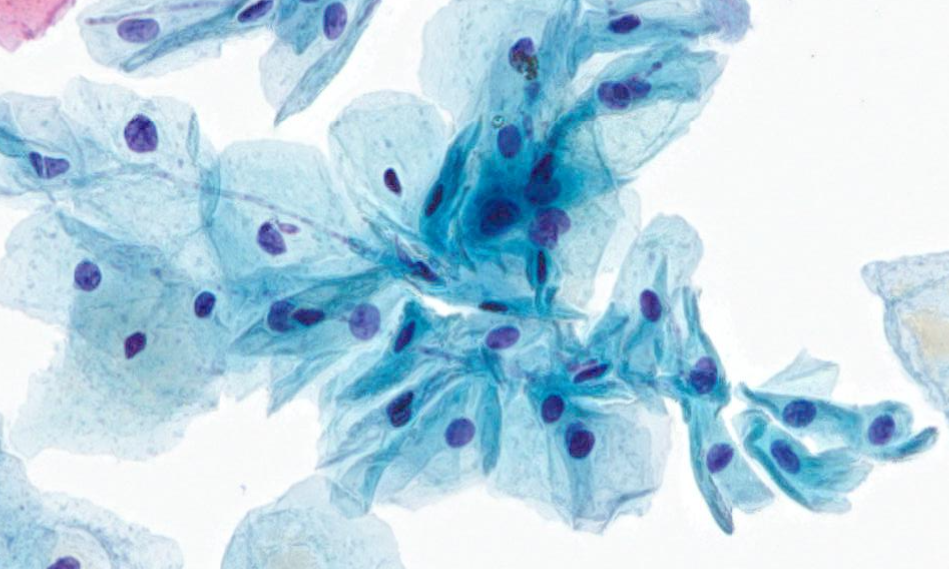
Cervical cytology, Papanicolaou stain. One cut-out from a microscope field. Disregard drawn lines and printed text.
Read as Candida spp.